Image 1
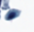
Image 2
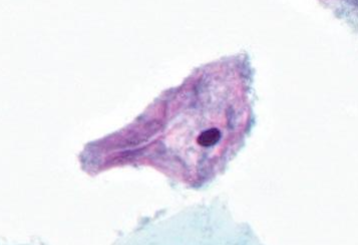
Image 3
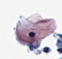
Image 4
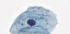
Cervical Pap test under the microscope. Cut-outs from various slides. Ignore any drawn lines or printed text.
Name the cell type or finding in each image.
Image 1: squamous metaplasia
Image 2: superficial squamous cell(s)
Image 3: superficial squamous cell(s)
Image 4: intermediate squamous cell(s)